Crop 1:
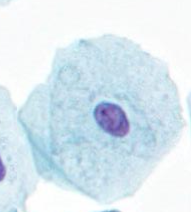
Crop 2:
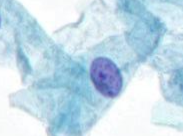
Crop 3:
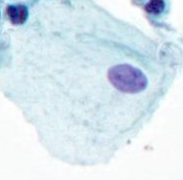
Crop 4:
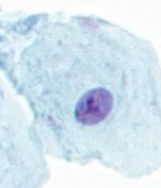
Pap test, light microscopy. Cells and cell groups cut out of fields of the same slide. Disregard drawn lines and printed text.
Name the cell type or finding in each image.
Crop 1: intermediate squamous cell(s)
Crop 2: intermediate squamous cell(s)
Crop 3: intermediate squamous cell(s)
Crop 4: intermediate squamous cell(s)